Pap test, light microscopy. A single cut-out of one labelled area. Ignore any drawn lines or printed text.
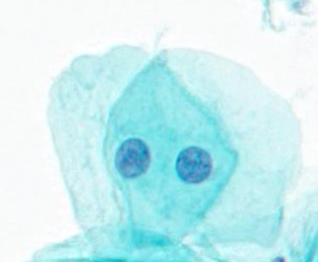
Interpretation: intermediate squamous cell(s).